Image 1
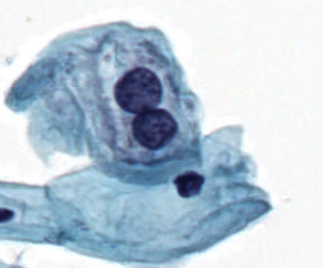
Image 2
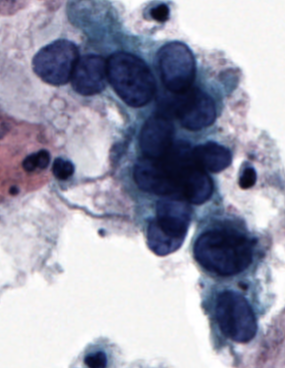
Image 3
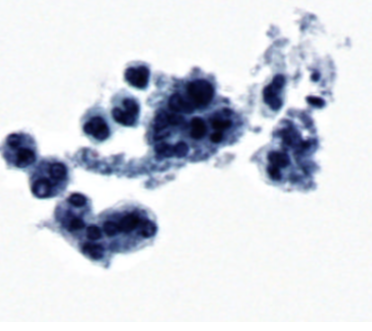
Gynecologic cytology (Pap test).
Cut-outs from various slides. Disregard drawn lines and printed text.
Image 1: atypical squamous cells of undetermined significance (ASC-US)
Image 2: endometrial cells
Image 3: polymorphonuclear neutrophil(s)